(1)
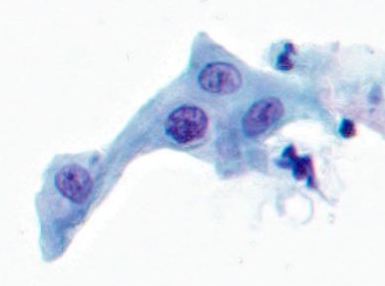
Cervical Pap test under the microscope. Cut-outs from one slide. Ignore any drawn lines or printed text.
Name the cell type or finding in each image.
Squamous metaplasia.
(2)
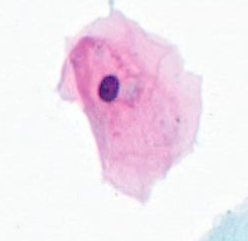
Seen here: superficial squamous cell(s) (category: normal cellular component).
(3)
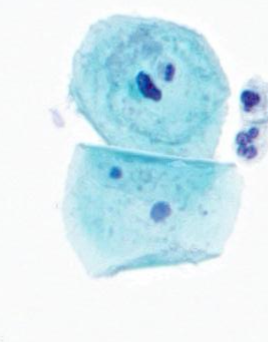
Interpretation: superficial squamous cell(s).